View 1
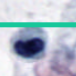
Papanicolaou-stained cervical cytology.
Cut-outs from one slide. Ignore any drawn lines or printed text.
{"finding": "neutrophil(s)"}
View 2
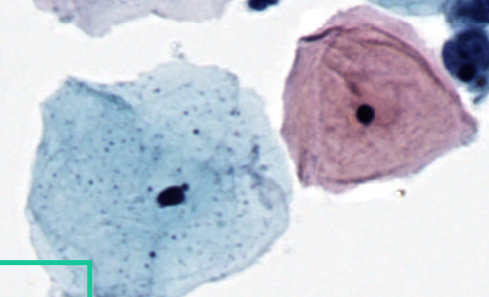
{"finding": "superficial squamous cell(s)", "category": "normal cellular component"}
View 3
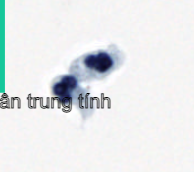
{"finding": "neutrophil(s)"}